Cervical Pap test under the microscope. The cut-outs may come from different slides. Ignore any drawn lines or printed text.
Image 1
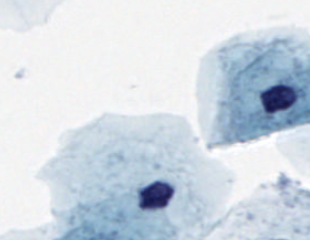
Superficial squamous cell(s).
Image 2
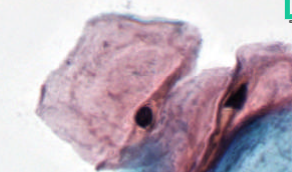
Superficial squamous cell(s). Category: normal cellular component.
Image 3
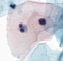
Superficial squamous cell(s). Category: normal cellular component.